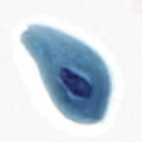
Gynecologic cytology (Pap test).
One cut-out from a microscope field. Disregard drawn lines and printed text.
Read as squamous metaplasia.